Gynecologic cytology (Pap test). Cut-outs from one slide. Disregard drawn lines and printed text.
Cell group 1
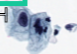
The finding here is atypical squamous cells, cannot exclude HSIL (ASC-H).
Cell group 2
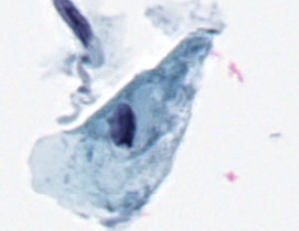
Interpretation: intermediate squamous cell(s).
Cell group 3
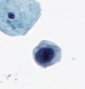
Read as HSIL.